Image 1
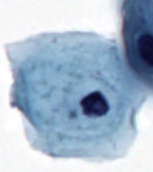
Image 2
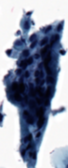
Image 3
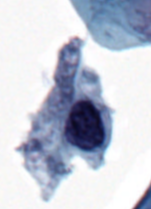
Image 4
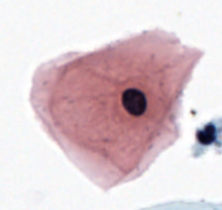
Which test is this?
Pap test, light microscopy.
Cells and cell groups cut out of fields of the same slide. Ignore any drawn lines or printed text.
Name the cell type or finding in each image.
Image 1: ASC-US
Image 2: endocervical cell(s)
Image 3: LSIL
Image 4: superficial squamous cell(s)